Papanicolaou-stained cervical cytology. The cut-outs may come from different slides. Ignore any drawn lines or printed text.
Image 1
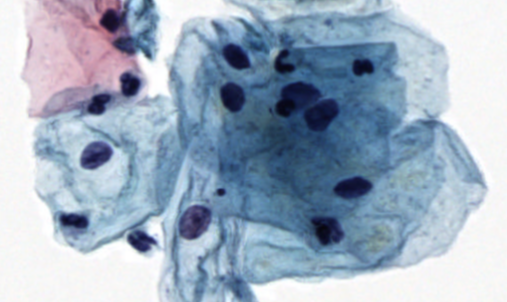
Finding: intermediate squamous cell(s)
Category: normal cellular component
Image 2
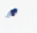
Finding: polymorphonuclear neutrophil(s)
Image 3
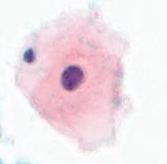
Finding: superficial squamous cell(s)
Category: normal cellular component